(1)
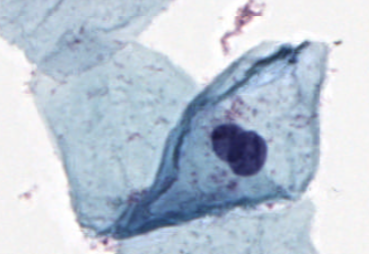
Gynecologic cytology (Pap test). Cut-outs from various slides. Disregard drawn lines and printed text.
{"finding": "intermediate squamous cell(s)", "category": "normal cellular component"}
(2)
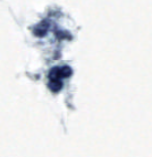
{"finding": "neutrophil(s)"}
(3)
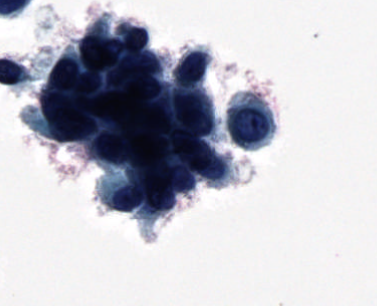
{"finding": "HSIL", "category": "epithelial cell abnormality, squamous"}